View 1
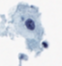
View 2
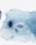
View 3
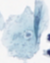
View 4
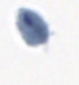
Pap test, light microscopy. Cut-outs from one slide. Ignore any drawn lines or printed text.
View 1: squamous cell(s) with repair
View 2: squamous cell(s) with a perinuclear halo
View 3: squamous cell(s) with a perinuclear halo
View 4: Trichomonas vaginalis